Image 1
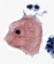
Cervical cytology, Papanicolaou stain.
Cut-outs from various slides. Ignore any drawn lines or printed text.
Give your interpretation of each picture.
Seen here: superficial squamous cell(s) (category: normal cellular component).
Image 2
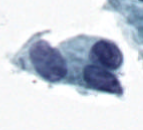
Interpretation: endocervical cell(s).
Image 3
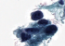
Read as HSIL.
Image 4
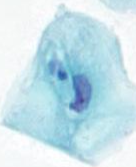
Intermediate squamous cell(s).
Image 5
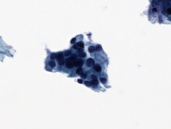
Endocervical cell(s).